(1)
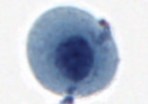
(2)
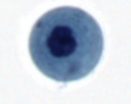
Cervical Pap test under the microscope.
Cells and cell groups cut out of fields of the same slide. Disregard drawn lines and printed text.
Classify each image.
Image 1: parabasal cell(s)
Image 2: parabasal cell(s)